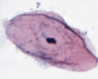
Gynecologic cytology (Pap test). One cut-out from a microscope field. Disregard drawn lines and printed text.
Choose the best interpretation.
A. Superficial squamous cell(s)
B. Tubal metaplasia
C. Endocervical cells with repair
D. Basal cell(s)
A. Superficial squamous cell(s)